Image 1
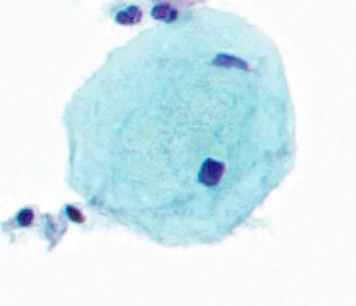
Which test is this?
Cervical cytology, Papanicolaou stain.
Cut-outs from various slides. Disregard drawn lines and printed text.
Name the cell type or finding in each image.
Superficial squamous cell(s). Category: normal cellular component.
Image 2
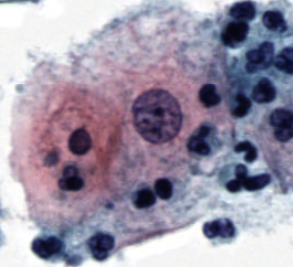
The finding here is Gardnerella vaginalis (shift in flora suggestive of bacterial vaginosis).